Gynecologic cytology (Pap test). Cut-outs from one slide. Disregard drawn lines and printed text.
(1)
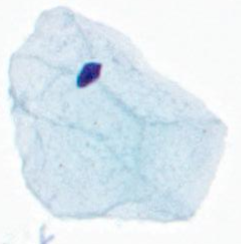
The finding here is superficial squamous cell(s).
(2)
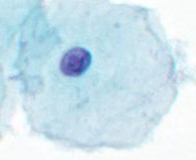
Intermediate squamous cell(s).